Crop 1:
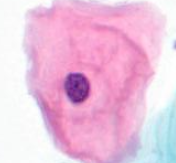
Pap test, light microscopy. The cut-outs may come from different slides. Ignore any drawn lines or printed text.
This shows superficial squamous cell(s).
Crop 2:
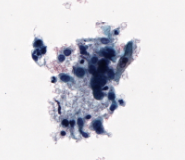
Interpretation: squamous cell carcinoma (SCC).
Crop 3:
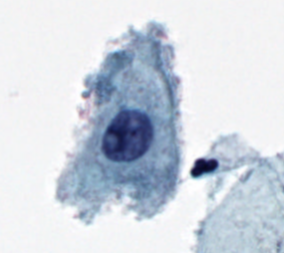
Interpretation: intermediate squamous cell(s).
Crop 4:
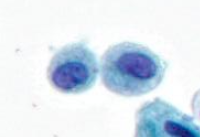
The finding here is ASC-H.
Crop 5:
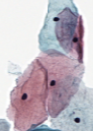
This shows superficial squamous cell(s).